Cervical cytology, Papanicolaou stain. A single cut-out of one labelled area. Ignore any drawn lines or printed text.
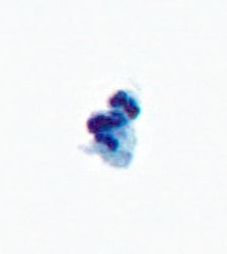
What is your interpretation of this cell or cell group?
Polymorphonuclear neutrophil(s).